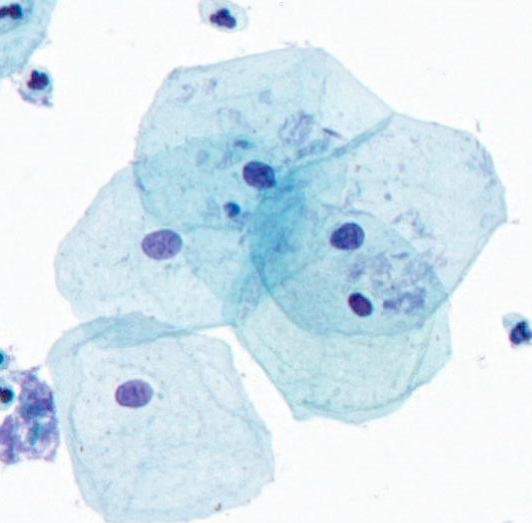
Papanicolaou-stained cervical cytology.
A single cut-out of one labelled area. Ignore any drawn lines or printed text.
Seen here: intermediate squamous cell(s) (category: normal cellular component).